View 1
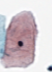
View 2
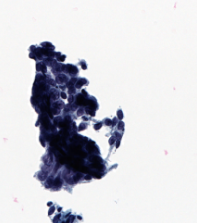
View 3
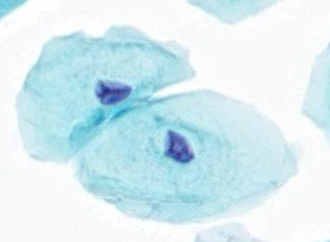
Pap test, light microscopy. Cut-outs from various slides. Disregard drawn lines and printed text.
View 1: superficial squamous cell(s)
View 2: high-grade squamous intraepithelial lesion (HSIL)
View 3: intermediate squamous cell(s)